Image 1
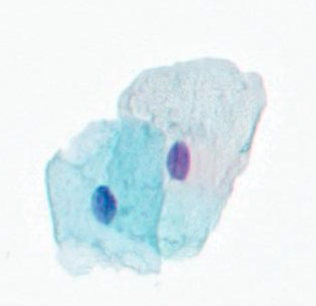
Papanicolaou-stained cervical cytology.
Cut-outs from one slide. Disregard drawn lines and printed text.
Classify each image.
Seen here: intermediate squamous cell(s) (category: normal cellular component).
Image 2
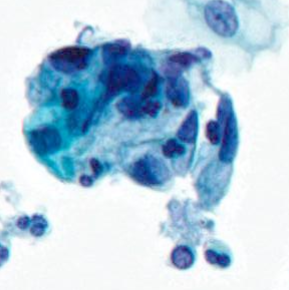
Seen here: endocervical glandular cell(s) (category: normal cellular component).
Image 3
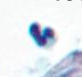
The finding here is neutrophil(s).
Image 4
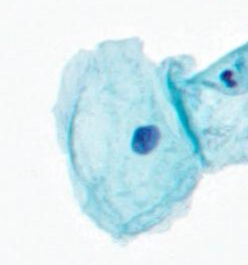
Intermediate squamous cell(s).
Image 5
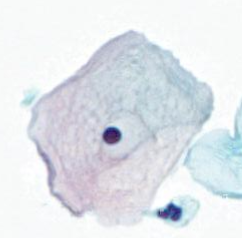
Superficial squamous cell(s).